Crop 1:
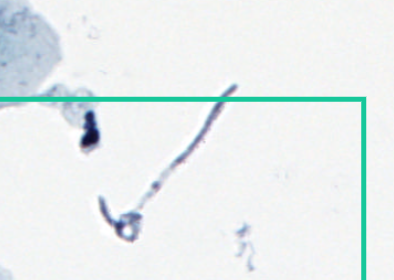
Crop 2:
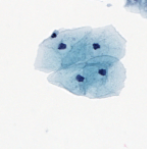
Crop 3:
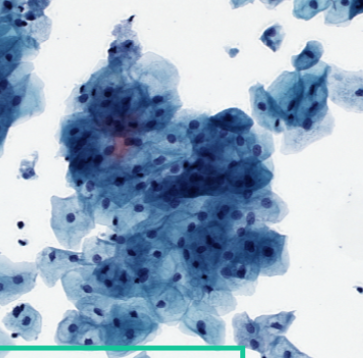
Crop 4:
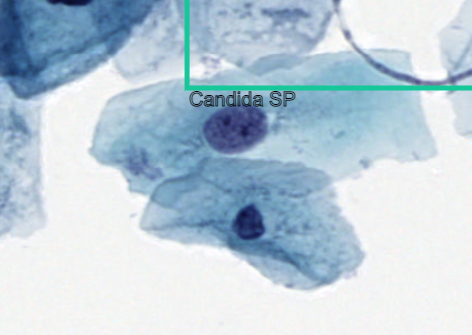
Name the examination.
Gynecologic cytology (Pap test).
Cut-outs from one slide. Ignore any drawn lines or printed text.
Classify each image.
Crop 1: fungal organisms morphologically consistent with Candida spp.
Crop 2: intermediate squamous cell(s)
Crop 3: intermediate squamous cell(s)
Crop 4: fungal organisms morphologically consistent with Candida spp.